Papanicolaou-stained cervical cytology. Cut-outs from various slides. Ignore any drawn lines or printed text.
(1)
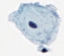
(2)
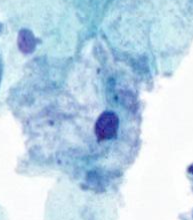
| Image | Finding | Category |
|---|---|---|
| 1 | intermediate squamous cell(s) | normal cellular component |
| 2 | shift in flora suggestive of bacterial vaginosis | organism |